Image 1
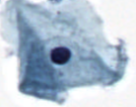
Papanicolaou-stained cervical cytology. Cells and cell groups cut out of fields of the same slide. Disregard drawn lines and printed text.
Interpretation: intermediate squamous cell(s).
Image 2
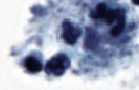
This shows neutrophil(s).
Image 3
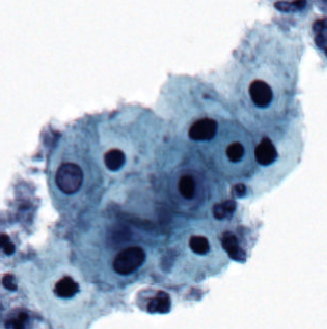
Parabasal cell(s). Category: normal cellular component.
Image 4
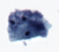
Seen here: Gardnerella vaginalis (shift in flora suggestive of bacterial vaginosis) (category: organism).
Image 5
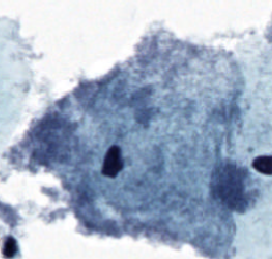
Interpretation: Gardnerella vaginalis (shift in flora suggestive of bacterial vaginosis).
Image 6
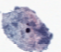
Seen here: Gardnerella vaginalis (shift in flora suggestive of bacterial vaginosis) (category: organism).
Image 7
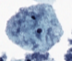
Read as Gardnerella vaginalis (shift in flora suggestive of bacterial vaginosis).
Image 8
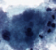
Interpretation: Gardnerella vaginalis (shift in flora suggestive of bacterial vaginosis).